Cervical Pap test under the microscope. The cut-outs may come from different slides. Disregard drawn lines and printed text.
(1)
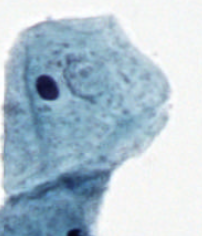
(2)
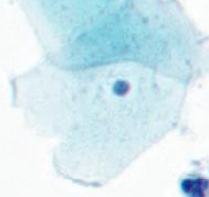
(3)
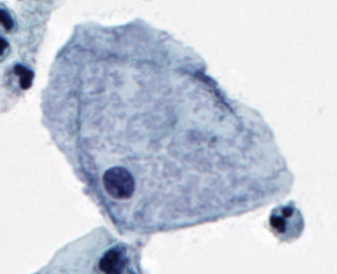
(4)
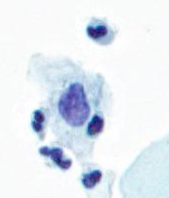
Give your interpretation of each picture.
Image 1: superficial squamous cell(s)
Image 2: superficial squamous cell(s)
Image 3: intermediate squamous cell(s)
Image 4: low-grade squamous intraepithelial lesion (LSIL)